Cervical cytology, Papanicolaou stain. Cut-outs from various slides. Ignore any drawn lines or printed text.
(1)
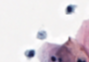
Finding: Trichomonas vaginalis
Category: organism
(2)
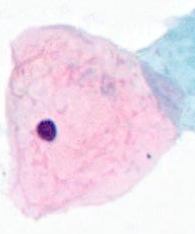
Finding: superficial squamous cell(s)
Category: normal cellular component